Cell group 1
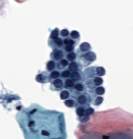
Pap test, light microscopy.
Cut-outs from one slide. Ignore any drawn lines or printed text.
This shows endocervical cell(s).
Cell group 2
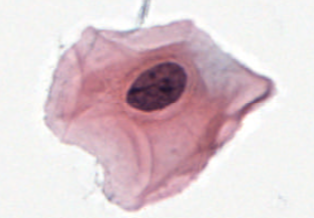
Low-grade squamous intraepithelial lesion (LSIL). Category: epithelial cell abnormality, squamous.
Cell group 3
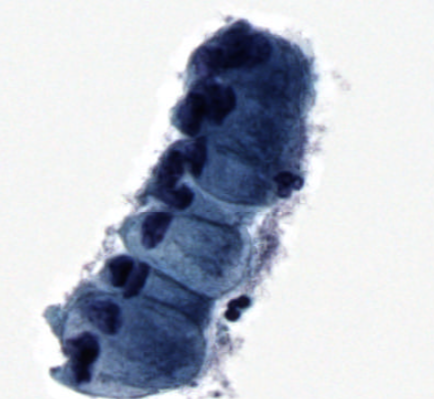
The finding here is endocervical cell(s).
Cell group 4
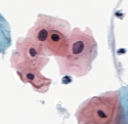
ASC-US. Category: epithelial cell abnormality, squamous.
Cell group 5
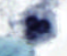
Interpretation: polymorphonuclear neutrophil(s).
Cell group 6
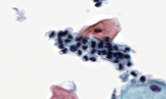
Read as polymorphonuclear neutrophil(s).